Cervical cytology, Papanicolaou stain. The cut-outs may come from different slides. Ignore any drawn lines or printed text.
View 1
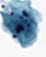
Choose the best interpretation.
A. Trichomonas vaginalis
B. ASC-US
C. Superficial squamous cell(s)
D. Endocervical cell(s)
B. ASC-US
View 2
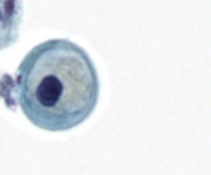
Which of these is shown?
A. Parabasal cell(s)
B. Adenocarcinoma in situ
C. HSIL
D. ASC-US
A. Parabasal cell(s)
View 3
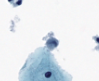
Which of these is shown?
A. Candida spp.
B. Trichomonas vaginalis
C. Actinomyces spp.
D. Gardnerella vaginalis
B. Trichomonas vaginalis